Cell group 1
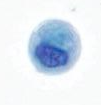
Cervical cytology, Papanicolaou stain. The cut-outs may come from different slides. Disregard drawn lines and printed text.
The finding here is histiocyte(s).
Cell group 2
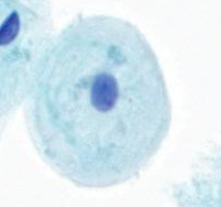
Seen here: intermediate squamous cell(s) (category: normal cellular component).
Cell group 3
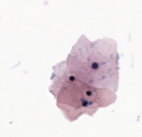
The finding here is superficial squamous cell(s).
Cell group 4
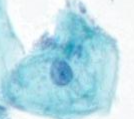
The finding here is intermediate squamous cell(s).
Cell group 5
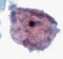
Seen here: Gardnerella vaginalis (category: organism).
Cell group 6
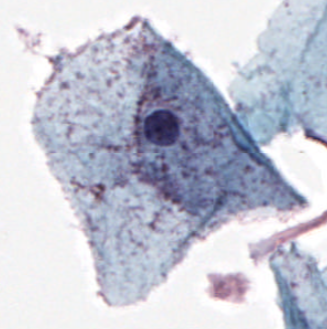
Interpretation: intermediate squamous cell(s).